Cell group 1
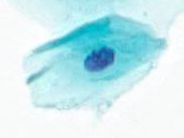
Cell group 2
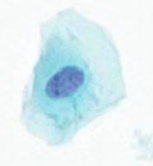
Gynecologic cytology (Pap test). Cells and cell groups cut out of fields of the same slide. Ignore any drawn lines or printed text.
{"cell_group_1": "intermediate squamous cell(s)", "cell_group_2": "intermediate squamous cell(s)"}